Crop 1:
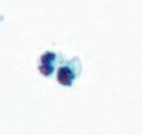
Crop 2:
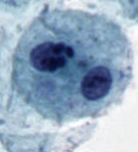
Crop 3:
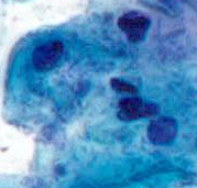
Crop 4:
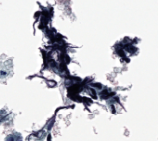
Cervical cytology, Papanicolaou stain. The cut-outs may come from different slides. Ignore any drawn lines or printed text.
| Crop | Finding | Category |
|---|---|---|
| 1 | polymorphonuclear neutrophil(s) | - |
| 2 | parabasal cell(s) | normal cellular component |
| 3 | Gardnerella vaginalis | organism |
| 4 | HSIL | epithelial cell abnormality, squamous |